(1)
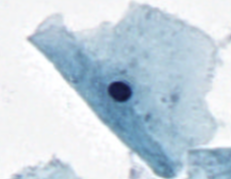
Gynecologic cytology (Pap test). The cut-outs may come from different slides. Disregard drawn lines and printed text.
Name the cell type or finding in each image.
Interpretation: superficial squamous cell(s).
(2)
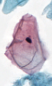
Seen here: superficial squamous cell(s) (category: normal cellular component).
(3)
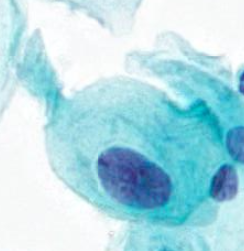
Atypical squamous cells, cannot exclude HSIL (ASC-H). Category: epithelial cell abnormality, squamous.
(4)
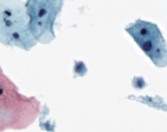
Trichomonas vaginalis. Category: organism.
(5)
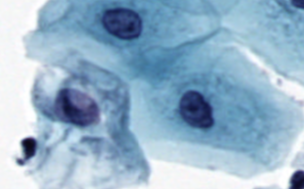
Intermediate squamous cell(s).
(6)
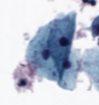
Intermediate squamous cell(s). Category: normal cellular component.